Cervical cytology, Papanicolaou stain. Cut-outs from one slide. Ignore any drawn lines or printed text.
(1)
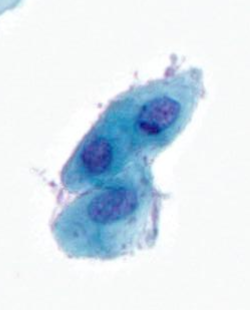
Read as squamous metaplasia.
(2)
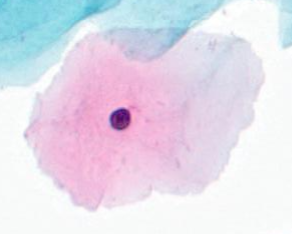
The finding here is superficial squamous cell(s).
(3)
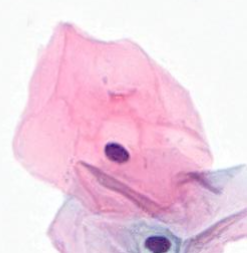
The finding here is superficial squamous cell(s).
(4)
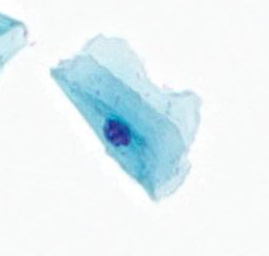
Read as intermediate squamous cell(s).
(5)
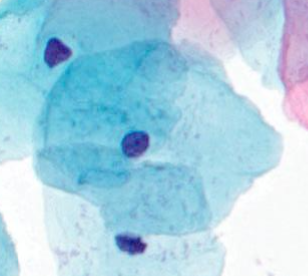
Interpretation: intermediate squamous cell(s).